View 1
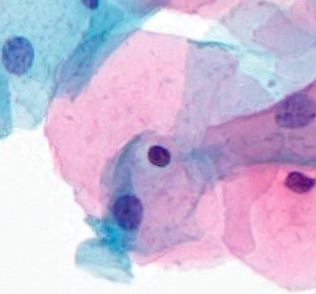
Papanicolaou-stained cervical cytology.
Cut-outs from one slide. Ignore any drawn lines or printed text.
Read as superficial squamous cell(s).
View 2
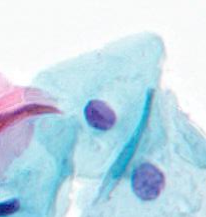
Intermediate squamous cell(s). Category: normal cellular component.